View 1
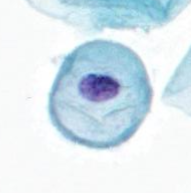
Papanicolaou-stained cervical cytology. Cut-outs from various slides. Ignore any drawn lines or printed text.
{"finding": "parabasal cell(s)", "category": "normal cellular component"}
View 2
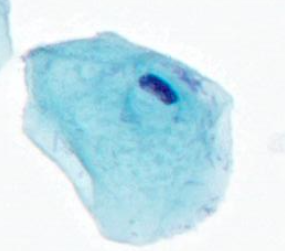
{"finding": "superficial squamous cell(s)", "category": "normal cellular component"}
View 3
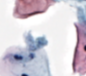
{"finding": "Trichomonas vaginalis", "category": "organism"}
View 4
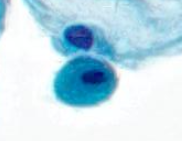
{"finding": "squamous metaplasia", "category": "non-neoplastic finding"}
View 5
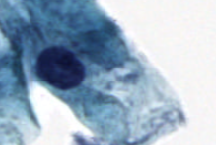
{"finding": "ASC-US", "category": "epithelial cell abnormality, squamous"}
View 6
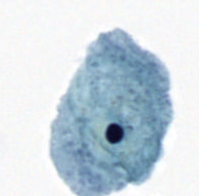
{"finding": "superficial squamous cell(s)", "category": "normal cellular component"}